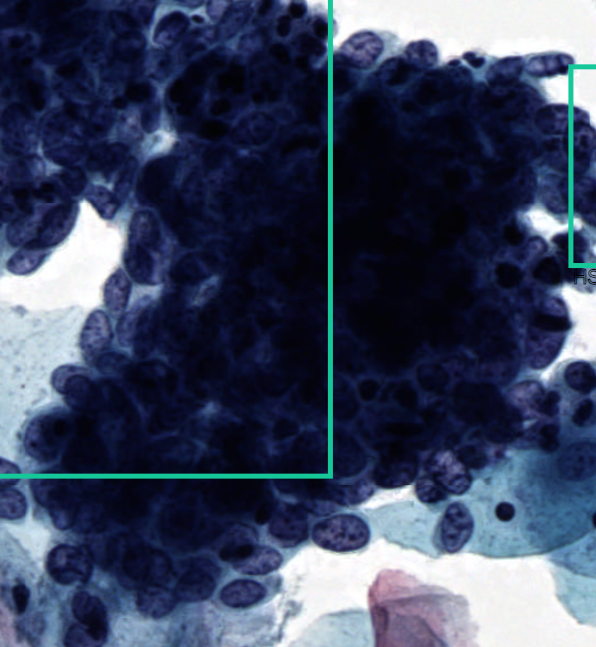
Pap test, light microscopy.
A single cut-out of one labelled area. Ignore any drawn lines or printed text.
Read as HSIL.